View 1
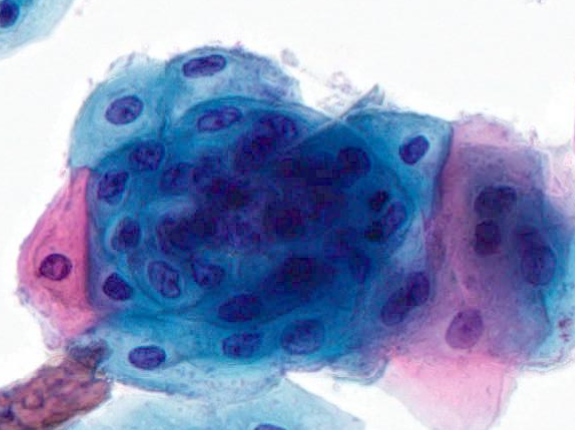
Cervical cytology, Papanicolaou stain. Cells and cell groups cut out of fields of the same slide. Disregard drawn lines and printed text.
Atypical squamous cells of undetermined significance (ASC-US).
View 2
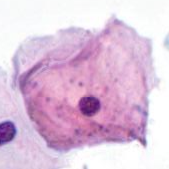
This shows superficial squamous cell(s).
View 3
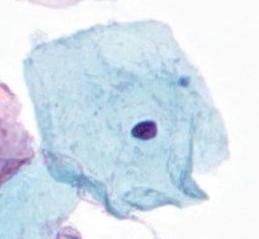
Interpretation: superficial squamous cell(s).
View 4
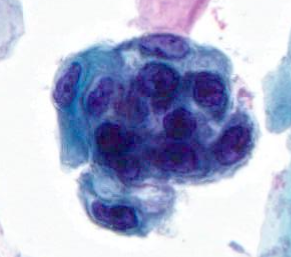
The finding here is high-grade squamous intraepithelial lesion (HSIL).
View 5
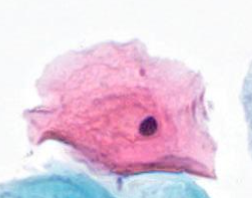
This shows superficial squamous cell(s).
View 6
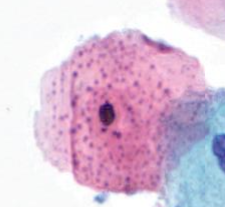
Superficial squamous cell(s). Category: normal cellular component.